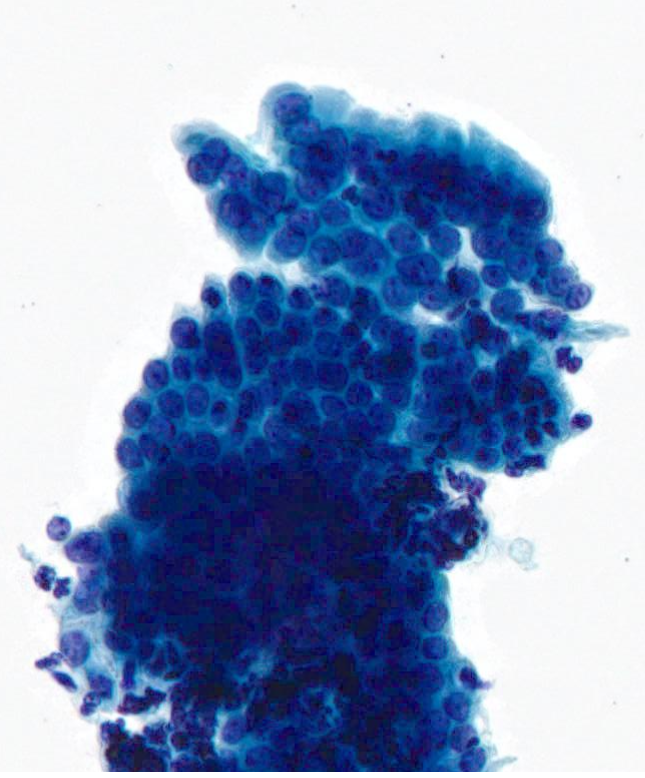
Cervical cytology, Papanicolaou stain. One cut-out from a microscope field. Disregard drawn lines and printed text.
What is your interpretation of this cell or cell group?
Endocervical cell(s). Category: normal cellular component.